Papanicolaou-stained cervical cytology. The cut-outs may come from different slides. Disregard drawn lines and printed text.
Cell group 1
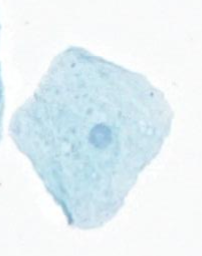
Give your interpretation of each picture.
Read as intermediate squamous cell(s).
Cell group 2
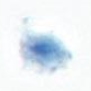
This shows Trichomonas vaginalis.
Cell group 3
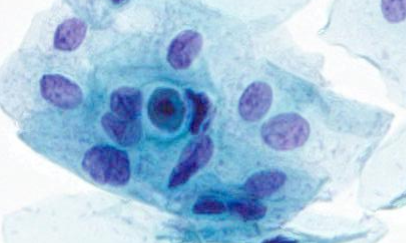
Seen here: low-grade squamous intraepithelial lesion (LSIL) (category: epithelial cell abnormality, squamous).
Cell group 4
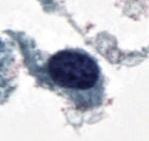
Atypical glandular cells, not otherwise specified (AGC-NOS). Category: epithelial cell abnormality, glandular.